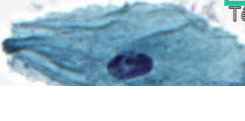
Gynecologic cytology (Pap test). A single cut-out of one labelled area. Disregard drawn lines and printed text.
The finding here is intermediate squamous cell(s).